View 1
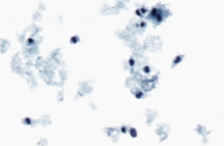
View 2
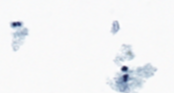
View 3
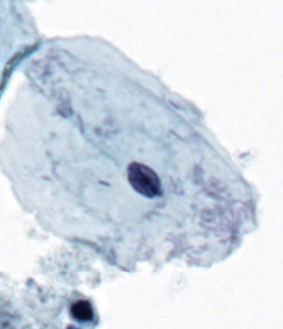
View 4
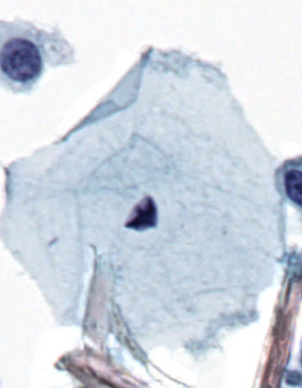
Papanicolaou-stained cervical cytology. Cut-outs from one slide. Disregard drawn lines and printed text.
View 1: polymorphonuclear neutrophil(s)
View 2: polymorphonuclear neutrophil(s)
View 3: intermediate squamous cell(s)
View 4: superficial squamous cell(s)